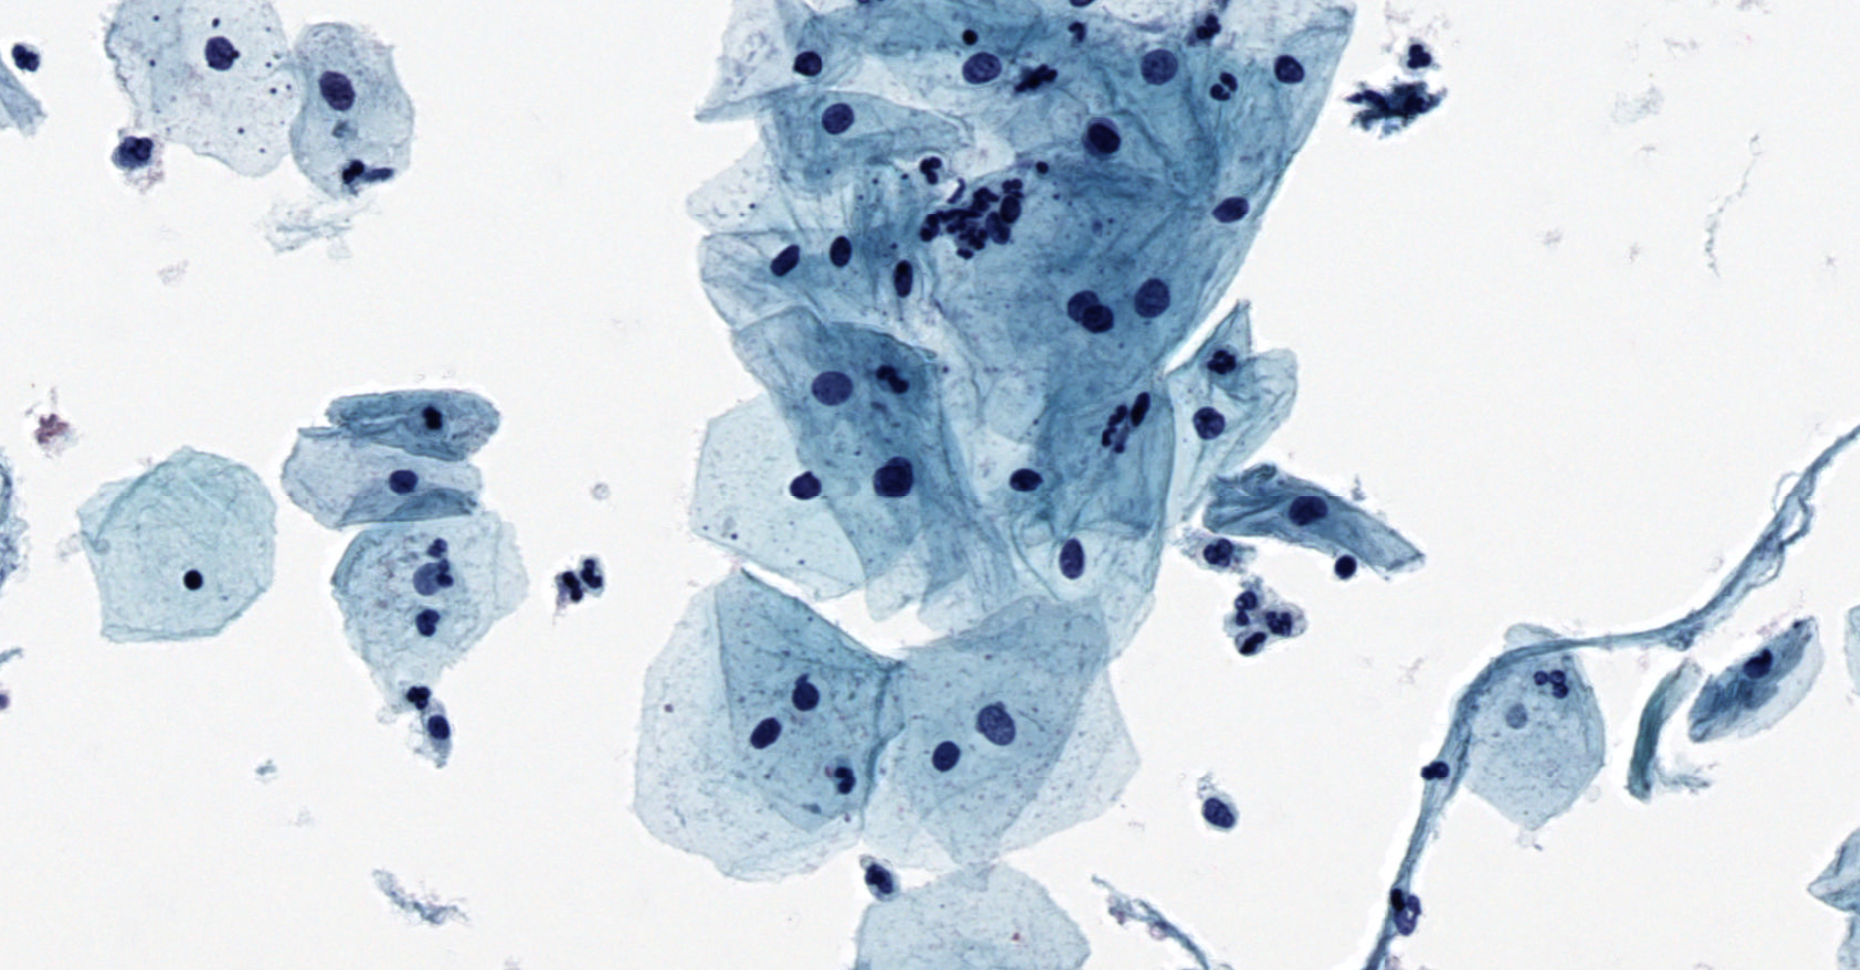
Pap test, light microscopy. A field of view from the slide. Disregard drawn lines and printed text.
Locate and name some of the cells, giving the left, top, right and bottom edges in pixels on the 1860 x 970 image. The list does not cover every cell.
Superficial squamous cell(s) at left=61, top=427, right=286, bottom=674
Intermediate squamous cell(s) at left=83, top=5, right=494, bottom=233
Intermediate squamous cell(s) at left=291, top=383, right=594, bottom=720
Intermediate squamous cell(s) at left=653, top=0, right=1403, bottom=954